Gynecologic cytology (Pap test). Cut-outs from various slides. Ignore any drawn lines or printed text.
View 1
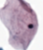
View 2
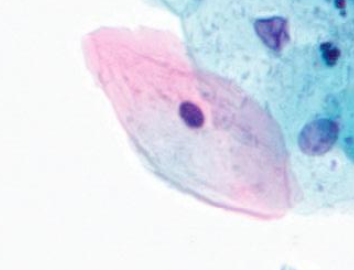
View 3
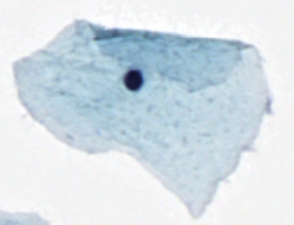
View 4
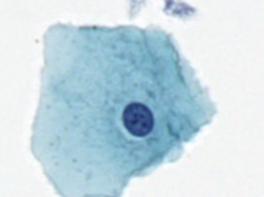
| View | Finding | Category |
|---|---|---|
| 1 | superficial squamous cell(s) | normal cellular component |
| 2 | superficial squamous cell(s) | normal cellular component |
| 3 | superficial squamous cell(s) | normal cellular component |
| 4 | intermediate squamous cell(s) | normal cellular component |